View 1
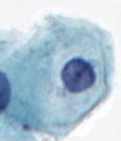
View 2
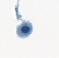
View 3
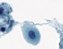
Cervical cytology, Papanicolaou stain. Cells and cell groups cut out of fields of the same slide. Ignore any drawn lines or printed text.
View 1: intermediate squamous cell(s)
View 2: parabasal cell(s)
View 3: parabasal cell(s)